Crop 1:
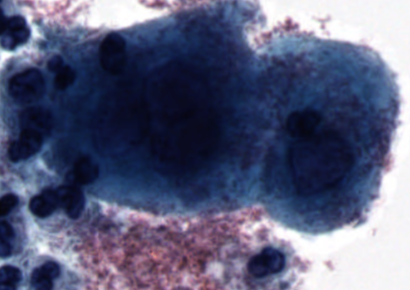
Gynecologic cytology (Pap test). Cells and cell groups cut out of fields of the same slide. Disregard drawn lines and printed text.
HSV-infected cell(s). Category: organism.
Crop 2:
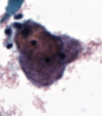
Interpretation: Gardnerella vaginalis.
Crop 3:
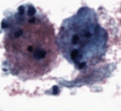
Gardnerella vaginalis.
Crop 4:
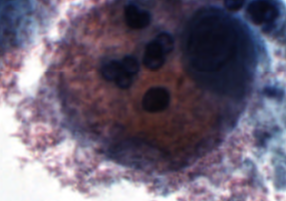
Read as Gardnerella vaginalis.
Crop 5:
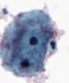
Gardnerella vaginalis. Category: organism.
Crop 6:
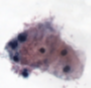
This shows Gardnerella vaginalis.